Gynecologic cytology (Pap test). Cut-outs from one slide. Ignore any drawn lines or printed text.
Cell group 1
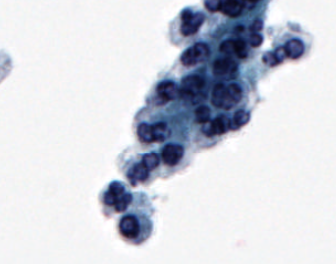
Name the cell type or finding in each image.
Read as neutrophil(s).
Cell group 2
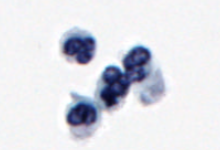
Interpretation: neutrophil(s).
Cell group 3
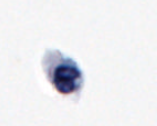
Interpretation: neutrophil(s).
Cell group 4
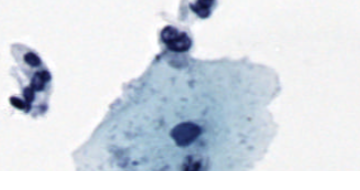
This shows intermediate squamous cell(s).